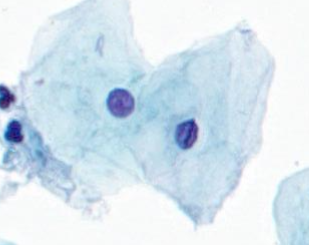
Cervical Pap test under the microscope.
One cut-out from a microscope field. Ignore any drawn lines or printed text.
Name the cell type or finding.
Intermediate squamous cell(s). Category: normal cellular component.